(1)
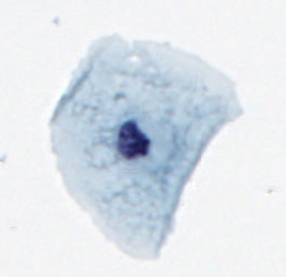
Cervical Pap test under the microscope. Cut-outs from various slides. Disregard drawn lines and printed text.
{"finding": "superficial squamous cell(s)", "category": "normal cellular component"}
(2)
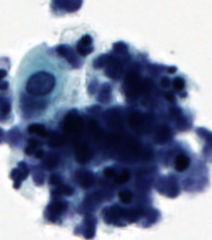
{"finding": "neutrophil(s)"}
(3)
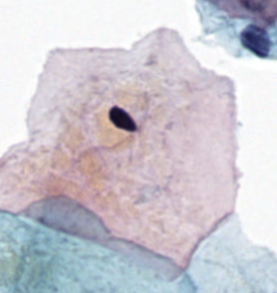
{"finding": "superficial squamous cell(s)", "category": "normal cellular component"}
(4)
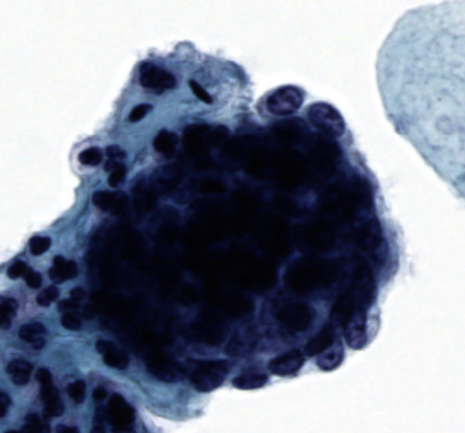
{"finding": "endometrial cells"}
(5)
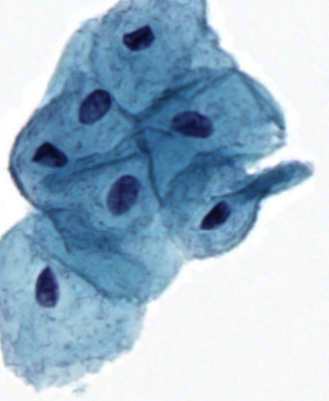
{"finding": "intermediate squamous cell(s)", "category": "normal cellular component"}
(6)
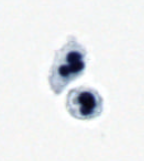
{"finding": "neutrophil(s)"}